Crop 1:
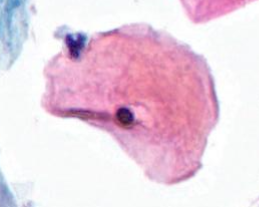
Cervical Pap test under the microscope.
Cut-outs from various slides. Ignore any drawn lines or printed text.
Interpretation: superficial squamous cell(s).
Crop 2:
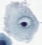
The finding here is squamous cell(s) with a perinuclear halo.
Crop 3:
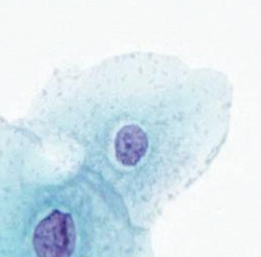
Read as squamous cell(s) with a perinuclear halo.